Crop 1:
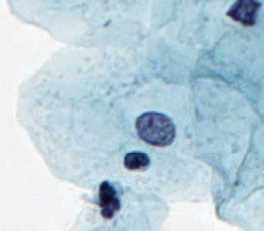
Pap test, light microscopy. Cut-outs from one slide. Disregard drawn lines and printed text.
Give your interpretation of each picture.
Intermediate squamous cell(s). Category: normal cellular component.
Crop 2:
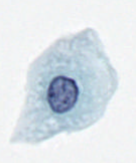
Seen here: intermediate squamous cell(s) (category: normal cellular component).
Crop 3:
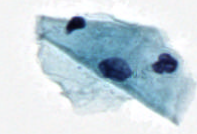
Read as intermediate squamous cell(s).